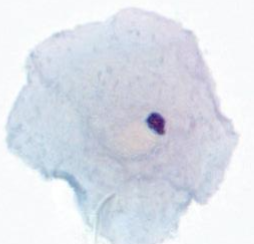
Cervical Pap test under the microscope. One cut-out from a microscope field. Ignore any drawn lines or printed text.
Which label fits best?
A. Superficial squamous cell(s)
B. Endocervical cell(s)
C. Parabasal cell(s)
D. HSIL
A. Superficial squamous cell(s)